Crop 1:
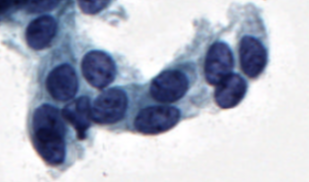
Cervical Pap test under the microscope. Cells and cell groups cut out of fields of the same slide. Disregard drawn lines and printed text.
HSIL.
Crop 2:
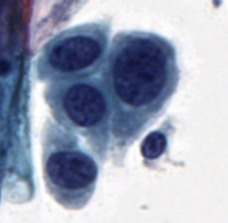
HSIL. Category: epithelial cell abnormality, squamous.
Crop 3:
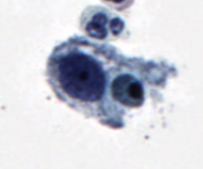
Read as HSIL.